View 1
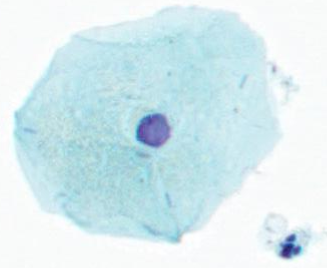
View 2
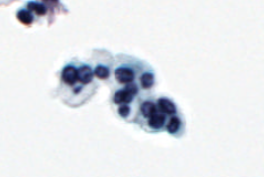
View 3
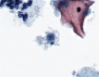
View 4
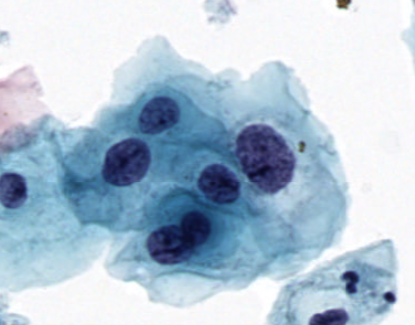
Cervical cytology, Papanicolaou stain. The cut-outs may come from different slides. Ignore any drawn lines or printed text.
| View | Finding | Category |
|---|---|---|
| 1 | intermediate squamous cell(s) | normal cellular component |
| 2 | polymorphonuclear neutrophil(s) | - |
| 3 | Trichomonas vaginalis | organism |
| 4 | low-grade squamous intraepithelial lesion (LSIL) | epithelial cell abnormality, squamous |